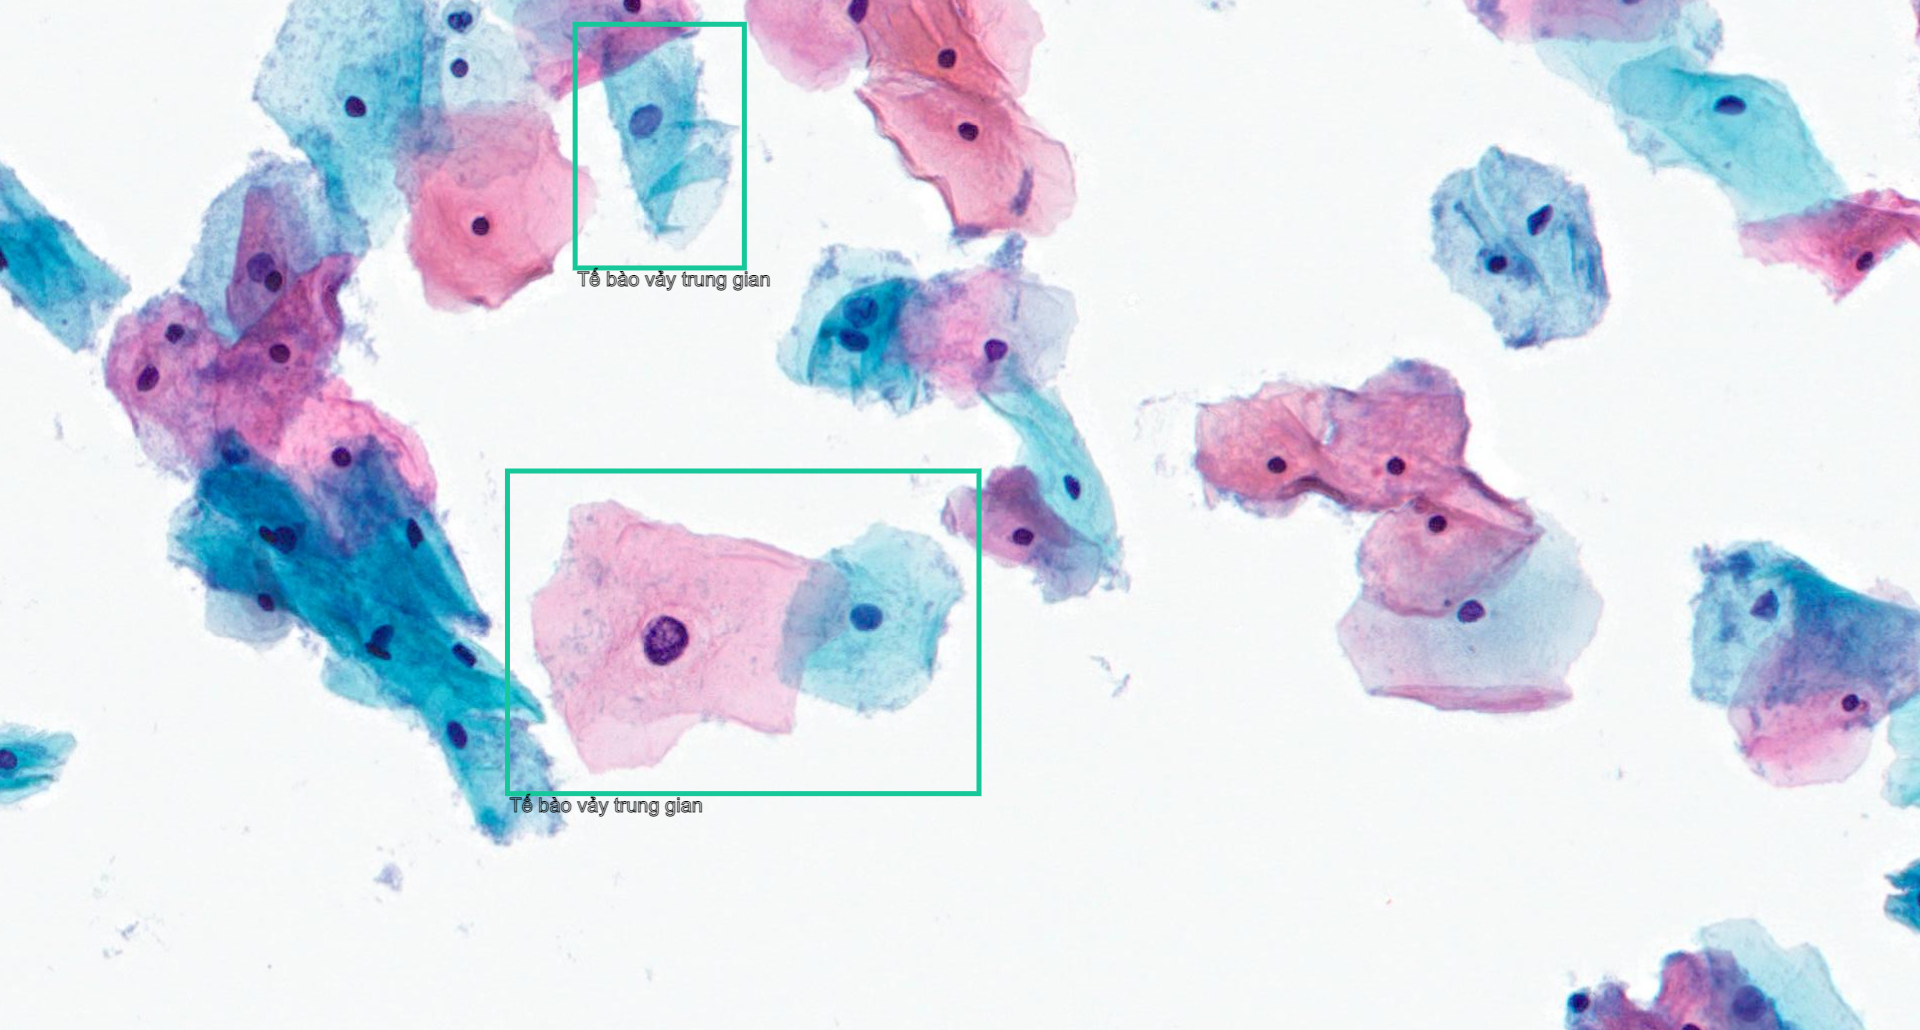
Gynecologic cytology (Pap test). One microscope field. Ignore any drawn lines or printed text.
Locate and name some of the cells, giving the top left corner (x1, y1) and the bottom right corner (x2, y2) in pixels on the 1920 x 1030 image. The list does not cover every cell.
- x1=507, y1=471, x2=979, y2=794: ASC-US
- x1=575, y1=24, x2=744, y2=268: intermediate squamous cell(s)
- x1=1153, y1=331, x2=1627, y2=773: superficial squamous cell(s)
- x1=1410, y1=115, x2=1633, y2=374: shift in flora suggestive of bacterial vaginosis
- x1=1595, y1=29, x2=1918, y2=320: superficial squamous cell(s)